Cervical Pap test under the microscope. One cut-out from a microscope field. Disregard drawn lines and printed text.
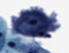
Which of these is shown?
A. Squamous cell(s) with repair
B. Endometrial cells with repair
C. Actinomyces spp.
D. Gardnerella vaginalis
D. Gardnerella vaginalis